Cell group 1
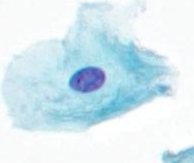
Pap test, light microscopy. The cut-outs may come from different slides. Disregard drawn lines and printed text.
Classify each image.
Intermediate squamous cell(s).
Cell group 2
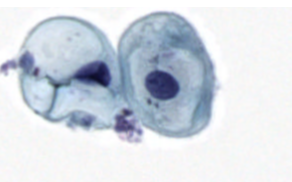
Parabasal cell(s). Category: normal cellular component.
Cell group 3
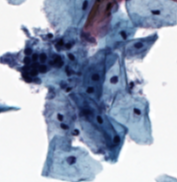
Shift in flora suggestive of bacterial vaginosis. Category: organism.
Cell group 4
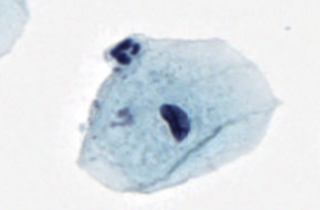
Seen here: superficial squamous cell(s) (category: normal cellular component).
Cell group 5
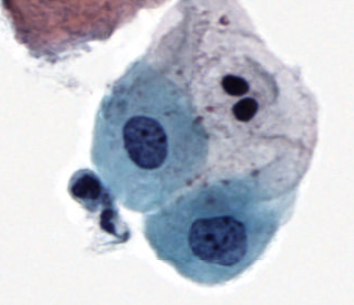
Read as ASC-US.
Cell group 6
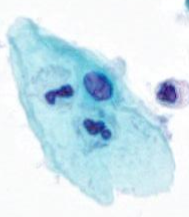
Interpretation: intermediate squamous cell(s).
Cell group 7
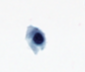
Seen here: atypical squamous cells, cannot exclude HSIL (ASC-H) (category: epithelial cell abnormality, squamous).
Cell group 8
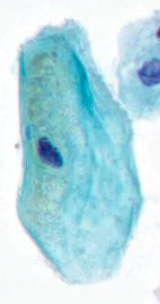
Intermediate squamous cell(s).